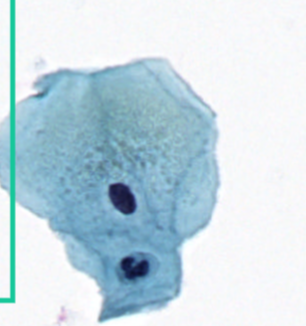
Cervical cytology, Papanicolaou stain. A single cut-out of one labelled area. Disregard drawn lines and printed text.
{"finding": "intermediate squamous cell(s)", "category": "normal cellular component"}